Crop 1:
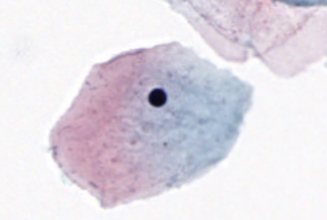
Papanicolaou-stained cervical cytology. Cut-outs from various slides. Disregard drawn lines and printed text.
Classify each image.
Superficial squamous cell(s). Category: normal cellular component.
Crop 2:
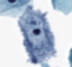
Interpretation: Gardnerella vaginalis (shift in flora suggestive of bacterial vaginosis).
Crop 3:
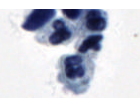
This shows polymorphonuclear neutrophil(s).
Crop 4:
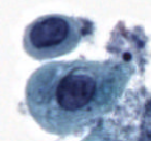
This shows ASC-H.
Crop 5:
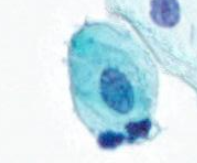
Interpretation: squamous metaplasia.
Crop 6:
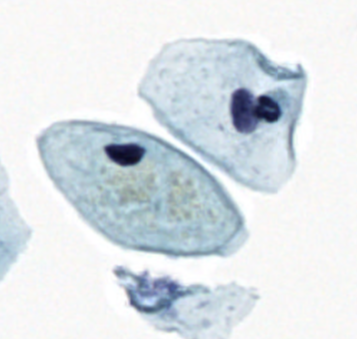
Superficial squamous cell(s). Category: normal cellular component.